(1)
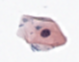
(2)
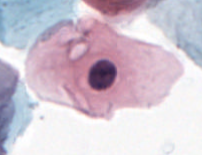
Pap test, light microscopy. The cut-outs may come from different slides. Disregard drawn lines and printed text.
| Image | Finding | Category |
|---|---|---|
| 1 | keratotic change | non-neoplastic finding |
| 2 | superficial squamous cell(s) | normal cellular component |